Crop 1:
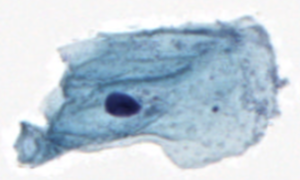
Cervical cytology, Papanicolaou stain.
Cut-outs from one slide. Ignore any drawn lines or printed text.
{"finding": "intermediate squamous cell(s)", "category": "normal cellular component"}
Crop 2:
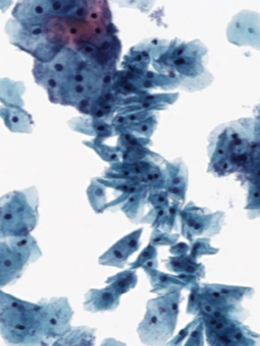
{"finding": "intermediate squamous cell(s)", "category": "normal cellular component"}